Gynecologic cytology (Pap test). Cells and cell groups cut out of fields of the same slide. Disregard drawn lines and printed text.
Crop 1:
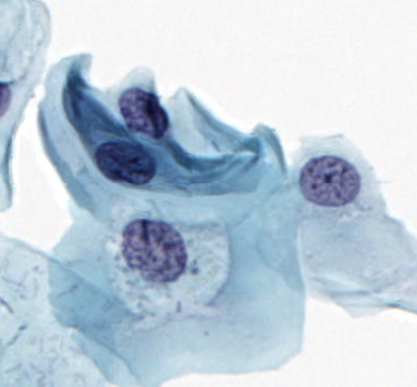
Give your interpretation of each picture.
LSIL.
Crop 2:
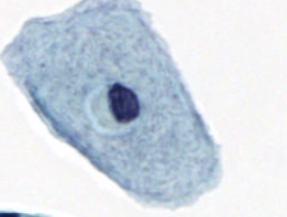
This shows intermediate squamous cell(s).
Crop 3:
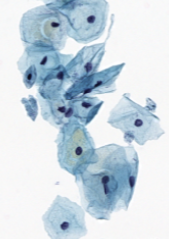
This shows intermediate squamous cell(s).
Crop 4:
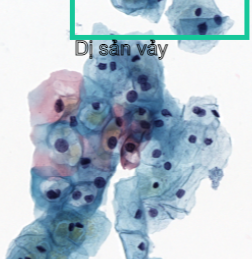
ASC-US.
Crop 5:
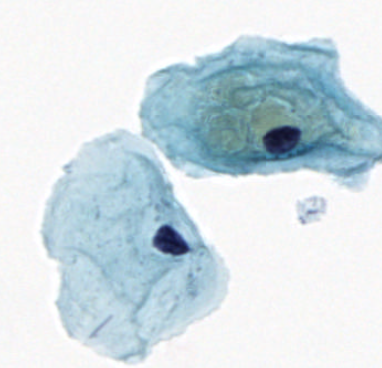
Intermediate squamous cell(s).